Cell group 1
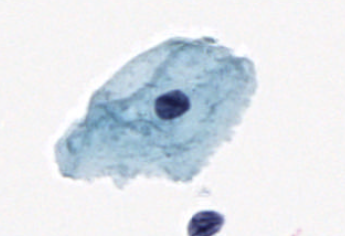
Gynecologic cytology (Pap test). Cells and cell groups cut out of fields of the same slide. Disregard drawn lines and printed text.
{"finding": "intermediate squamous cell(s)", "category": "normal cellular component"}
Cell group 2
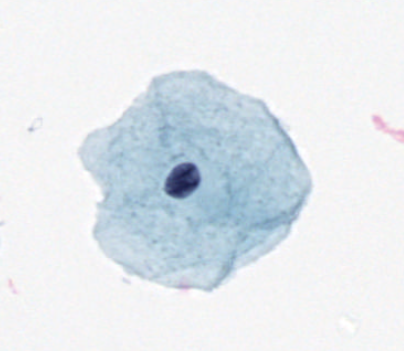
{"finding": "intermediate squamous cell(s)", "category": "normal cellular component"}
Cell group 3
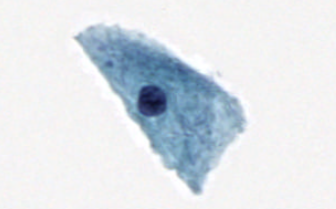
{"finding": "intermediate squamous cell(s)", "category": "normal cellular component"}
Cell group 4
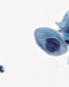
{"finding": "ASC-H", "category": "epithelial cell abnormality, squamous"}
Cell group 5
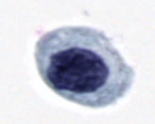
{"finding": "ASC-H", "category": "epithelial cell abnormality, squamous"}